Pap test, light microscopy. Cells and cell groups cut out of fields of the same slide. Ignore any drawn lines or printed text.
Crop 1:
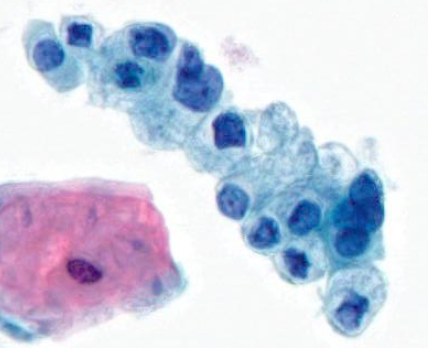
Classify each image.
Endocervical glandular cell(s).
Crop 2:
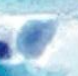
Seen here: Trichomonas vaginalis (category: organism).
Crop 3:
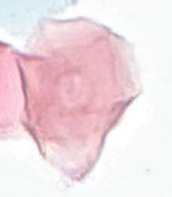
Interpretation: superficial squamous cell(s).
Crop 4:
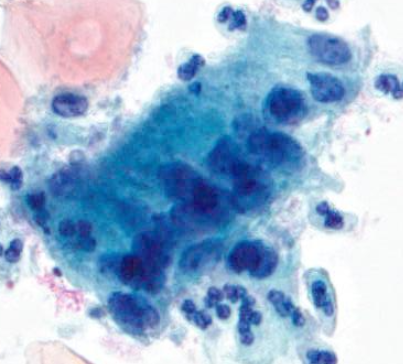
This shows endocervical glandular cell(s).
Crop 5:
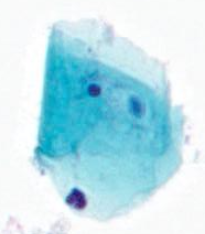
This shows superficial squamous cell(s).
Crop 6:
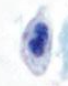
Neutrophil(s).
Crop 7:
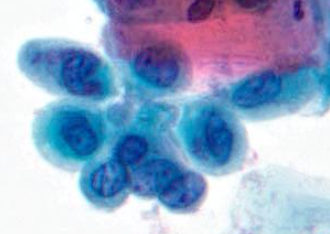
Interpretation: squamous metaplasia.
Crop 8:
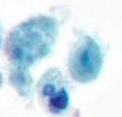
Trichomonas vaginalis.